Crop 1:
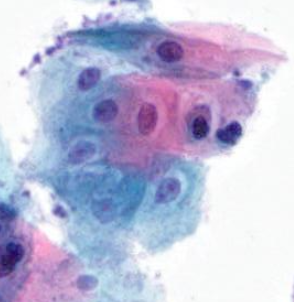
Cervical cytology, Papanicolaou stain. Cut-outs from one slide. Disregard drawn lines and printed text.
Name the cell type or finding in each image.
ASC-US.
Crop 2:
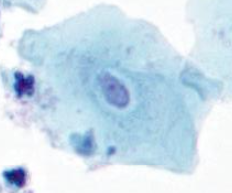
Squamous cell(s) with repair. Category: non-neoplastic finding.
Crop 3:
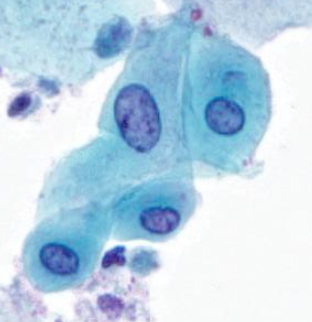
This shows squamous metaplasia.